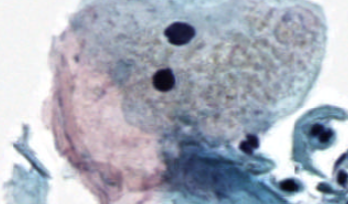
Gynecologic cytology (Pap test).
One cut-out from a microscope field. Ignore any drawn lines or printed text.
Seen here: superficial squamous cell(s) (category: normal cellular component).